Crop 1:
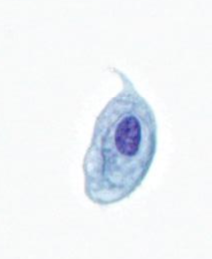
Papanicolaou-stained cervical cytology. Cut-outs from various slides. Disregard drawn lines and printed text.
This shows squamous metaplasia.
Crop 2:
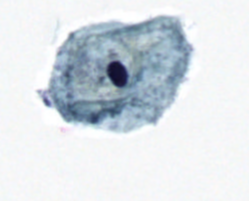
The finding here is superficial squamous cell(s).
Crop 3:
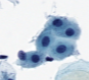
The finding here is squamous metaplasia.
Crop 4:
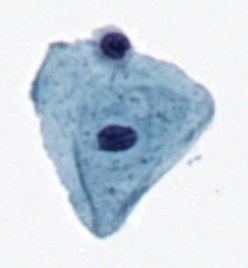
Intermediate squamous cell(s).